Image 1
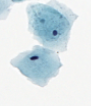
Cervical Pap test under the microscope.
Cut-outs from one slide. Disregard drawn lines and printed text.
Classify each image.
Seen here: superficial squamous cell(s) (category: normal cellular component).
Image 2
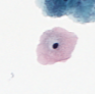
This shows superficial squamous cell(s).
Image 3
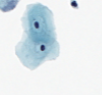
Superficial squamous cell(s).
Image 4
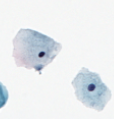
Superficial squamous cell(s).
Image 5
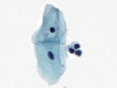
Interpretation: superficial squamous cell(s).